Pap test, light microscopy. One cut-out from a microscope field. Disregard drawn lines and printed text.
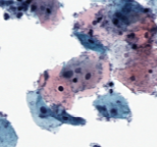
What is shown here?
Gardnerella vaginalis.